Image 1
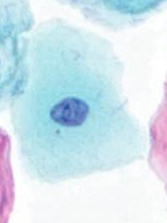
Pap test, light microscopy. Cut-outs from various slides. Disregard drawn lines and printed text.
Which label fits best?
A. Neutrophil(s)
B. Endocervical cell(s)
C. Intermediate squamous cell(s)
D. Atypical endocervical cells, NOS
C. Intermediate squamous cell(s)
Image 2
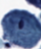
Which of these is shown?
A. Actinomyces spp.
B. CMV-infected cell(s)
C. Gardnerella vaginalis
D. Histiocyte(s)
C. Gardnerella vaginalis
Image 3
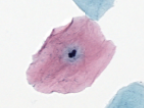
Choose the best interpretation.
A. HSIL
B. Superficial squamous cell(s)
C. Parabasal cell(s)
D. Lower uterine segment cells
B. Superficial squamous cell(s)